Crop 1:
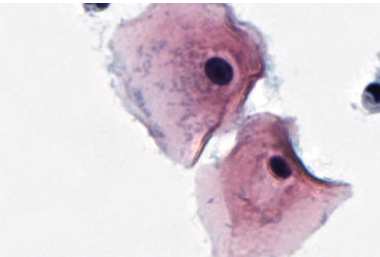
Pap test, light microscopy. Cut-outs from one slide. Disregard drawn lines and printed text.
This shows squamous cell(s) with a perinuclear halo.
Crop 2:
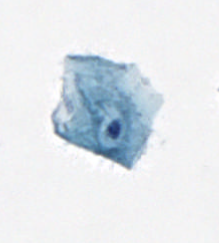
The finding here is squamous cell(s) with a perinuclear halo.
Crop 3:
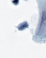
Seen here: Trichomonas vaginalis (category: organism).
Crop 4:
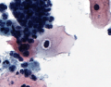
Squamous cell(s) with a perinuclear halo.